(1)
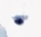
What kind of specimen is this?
Gynecologic cytology (Pap test).
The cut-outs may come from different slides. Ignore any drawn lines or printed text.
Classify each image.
Polymorphonuclear neutrophil(s).
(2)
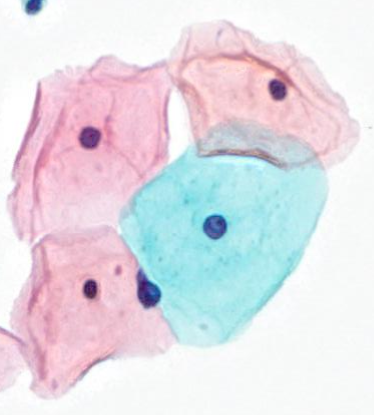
The finding here is superficial squamous cell(s).
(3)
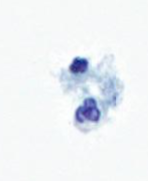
Read as polymorphonuclear neutrophil(s).
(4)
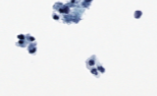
This shows polymorphonuclear neutrophil(s).
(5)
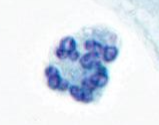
Polymorphonuclear neutrophil(s).
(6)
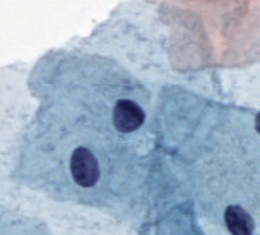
The finding here is intermediate squamous cell(s).
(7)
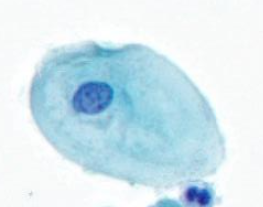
Read as intermediate squamous cell(s).
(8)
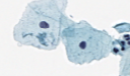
Seen here: intermediate squamous cell(s) (category: normal cellular component).